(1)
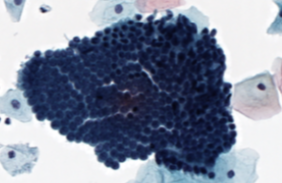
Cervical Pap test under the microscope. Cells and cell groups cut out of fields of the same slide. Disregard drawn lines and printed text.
Interpretation: endocervical glandular cell(s).
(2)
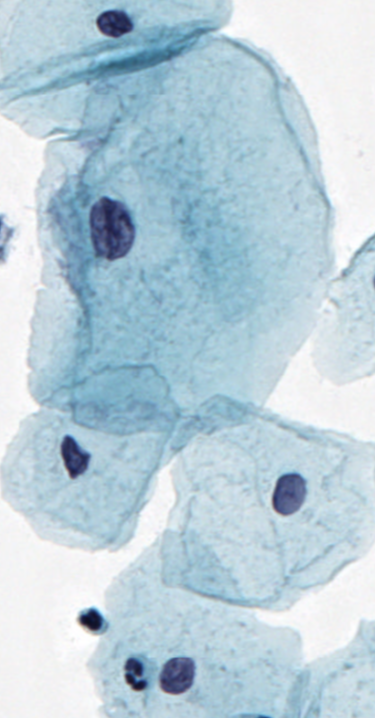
Read as intermediate squamous cell(s).
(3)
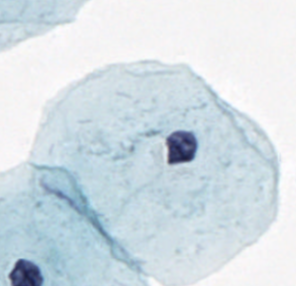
This shows intermediate squamous cell(s).
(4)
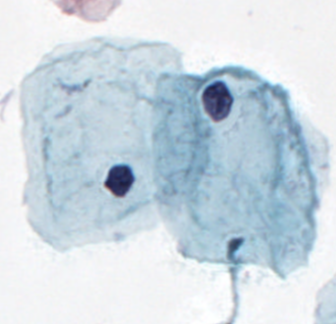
Intermediate squamous cell(s). Category: normal cellular component.
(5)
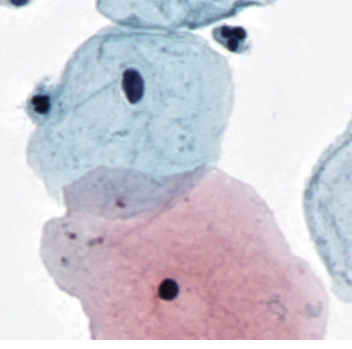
The finding here is superficial squamous cell(s).
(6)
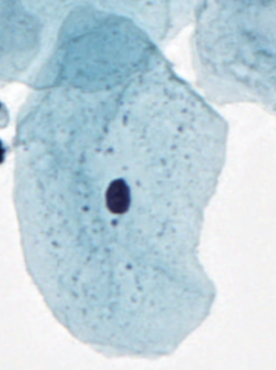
Superficial squamous cell(s). Category: normal cellular component.
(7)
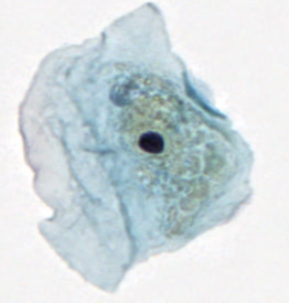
Read as superficial squamous cell(s).
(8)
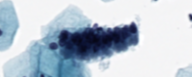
This shows endocervical glandular cell(s).